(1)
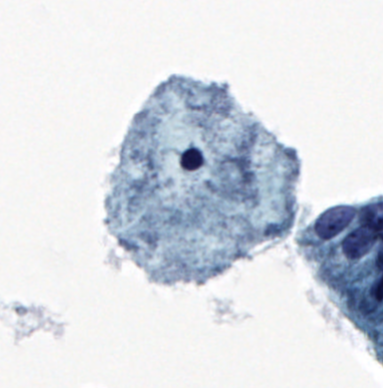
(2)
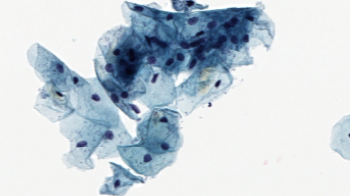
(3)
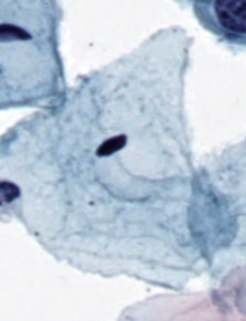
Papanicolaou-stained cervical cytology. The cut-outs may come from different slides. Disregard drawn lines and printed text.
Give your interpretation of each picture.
Image 1: superficial squamous cell(s)
Image 2: intermediate squamous cell(s)
Image 3: superficial squamous cell(s)